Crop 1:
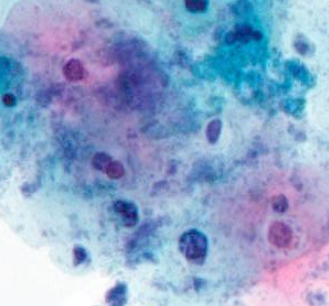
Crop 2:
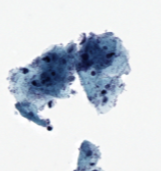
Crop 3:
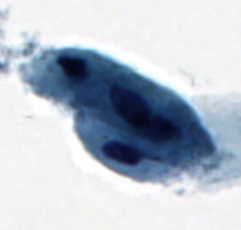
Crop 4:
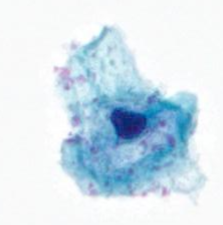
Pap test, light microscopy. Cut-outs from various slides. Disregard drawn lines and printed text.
Crop 1: shift in flora suggestive of bacterial vaginosis
Crop 2: shift in flora suggestive of bacterial vaginosis
Crop 3: parabasal cell(s)
Crop 4: atypical squamous cells of undetermined significance (ASC-US)